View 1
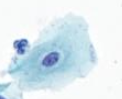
Papanicolaou-stained cervical cytology.
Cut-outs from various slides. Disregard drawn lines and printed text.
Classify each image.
Interpretation: superficial squamous cell(s).
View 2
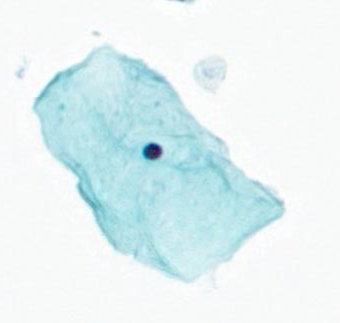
Read as superficial squamous cell(s).
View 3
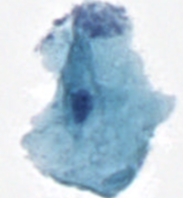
This shows superficial squamous cell(s).
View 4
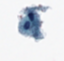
The finding here is parabasal cell(s).
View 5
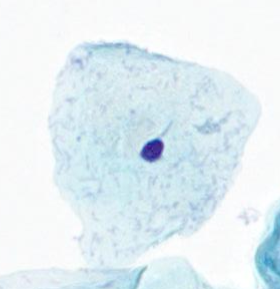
Interpretation: superficial squamous cell(s).